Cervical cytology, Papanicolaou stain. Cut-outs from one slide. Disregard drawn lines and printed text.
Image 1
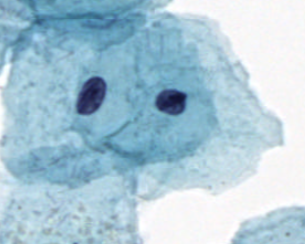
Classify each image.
Intermediate squamous cell(s). Category: normal cellular component.
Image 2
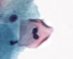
Atypical squamous cells of undetermined significance (ASC-US). Category: epithelial cell abnormality, squamous.
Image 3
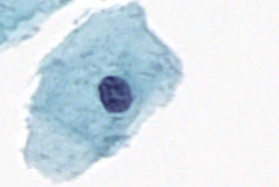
Intermediate squamous cell(s). Category: normal cellular component.
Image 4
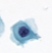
Read as atypical squamous cells of undetermined significance (ASC-US).
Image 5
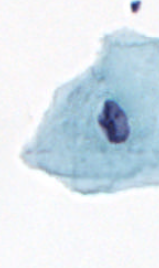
The finding here is intermediate squamous cell(s).
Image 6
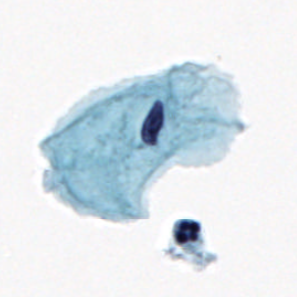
Intermediate squamous cell(s).
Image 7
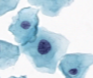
Atypical squamous cells of undetermined significance (ASC-US).
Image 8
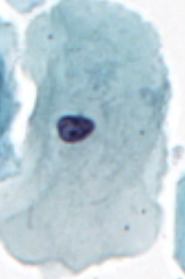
Intermediate squamous cell(s). Category: normal cellular component.